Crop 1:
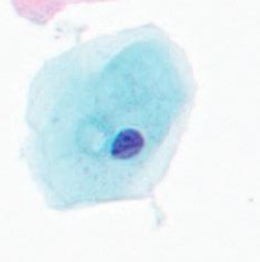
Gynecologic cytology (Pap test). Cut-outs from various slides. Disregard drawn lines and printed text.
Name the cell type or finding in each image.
Intermediate squamous cell(s).
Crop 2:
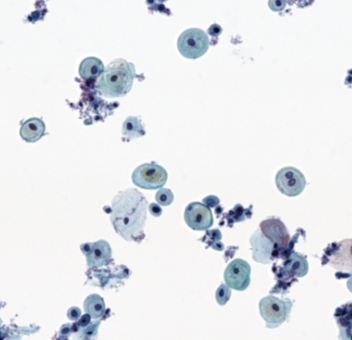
Read as parabasal cell(s).
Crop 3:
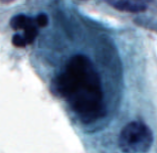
Interpretation: squamous cell(s) with repair.
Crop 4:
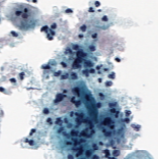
The finding here is neutrophil(s).
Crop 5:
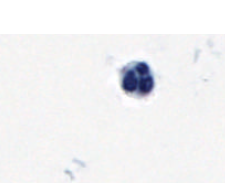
Read as neutrophil(s).
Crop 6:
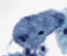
Seen here: shift in flora suggestive of bacterial vaginosis (category: organism).
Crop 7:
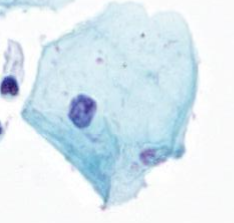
Read as intermediate squamous cell(s).
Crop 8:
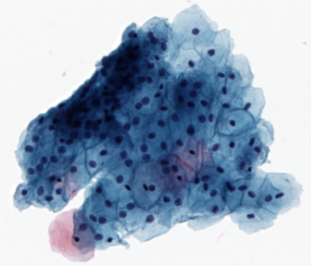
ASC-US.